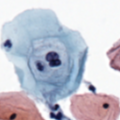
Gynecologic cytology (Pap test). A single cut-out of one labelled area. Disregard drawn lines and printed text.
LSIL.